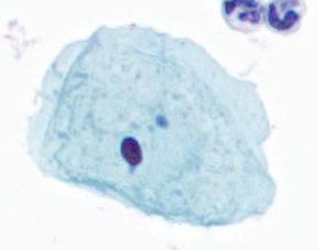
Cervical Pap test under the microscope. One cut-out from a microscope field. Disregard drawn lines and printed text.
Finding: superficial squamous cell(s)
Category: normal cellular component